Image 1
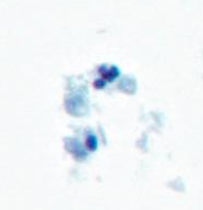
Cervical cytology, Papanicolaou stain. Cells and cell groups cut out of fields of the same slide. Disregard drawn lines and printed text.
Read as neutrophil(s).
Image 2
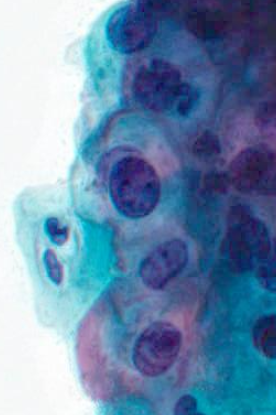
Interpretation: LSIL.